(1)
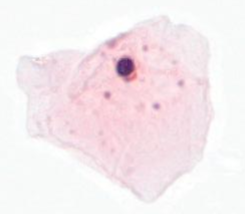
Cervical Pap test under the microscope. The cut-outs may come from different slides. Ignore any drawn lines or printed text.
Finding: superficial squamous cell(s)
Category: normal cellular component
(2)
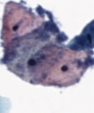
Finding: Gardnerella vaginalis (shift in flora suggestive of bacterial vaginosis)
Category: organism
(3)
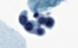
Finding: HSIL
Category: epithelial cell abnormality, squamous
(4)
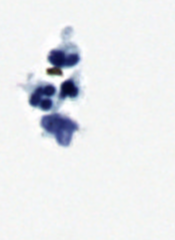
Finding: neutrophil(s)
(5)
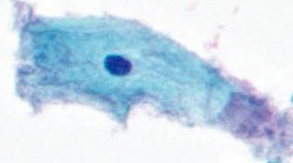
Finding: Gardnerella vaginalis (shift in flora suggestive of bacterial vaginosis)
Category: organism